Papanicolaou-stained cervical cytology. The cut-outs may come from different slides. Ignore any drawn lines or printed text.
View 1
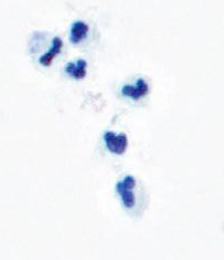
The finding here is neutrophil(s).
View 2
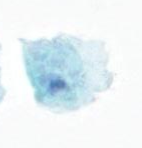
Trichomonas vaginalis. Category: organism.
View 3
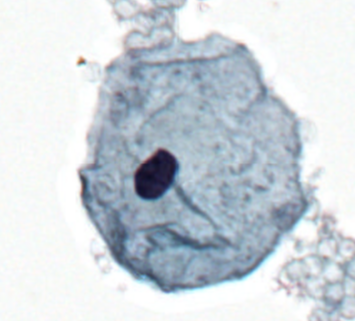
This shows intermediate squamous cell(s).
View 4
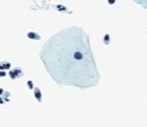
This shows intermediate squamous cell(s).
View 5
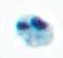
Read as neutrophil(s).
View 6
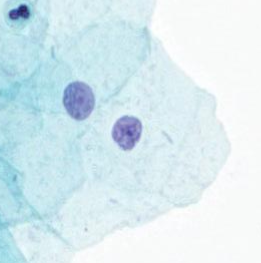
The finding here is intermediate squamous cell(s).
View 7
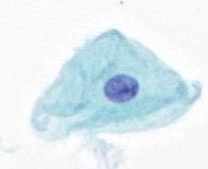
The finding here is intermediate squamous cell(s).
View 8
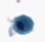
Squamous metaplasia. Category: non-neoplastic finding.